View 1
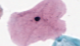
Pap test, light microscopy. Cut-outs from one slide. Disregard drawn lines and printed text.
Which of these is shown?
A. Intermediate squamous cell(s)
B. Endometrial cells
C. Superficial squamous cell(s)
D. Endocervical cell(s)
C. Superficial squamous cell(s)
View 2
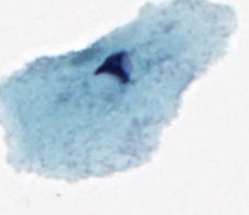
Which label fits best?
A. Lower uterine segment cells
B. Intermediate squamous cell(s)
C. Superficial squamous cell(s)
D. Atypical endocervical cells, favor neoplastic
B. Intermediate squamous cell(s)
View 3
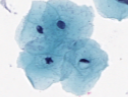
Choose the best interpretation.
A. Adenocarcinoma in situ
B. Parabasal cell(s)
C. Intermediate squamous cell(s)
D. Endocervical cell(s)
C. Intermediate squamous cell(s)